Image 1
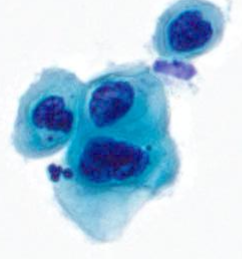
Cervical Pap test under the microscope.
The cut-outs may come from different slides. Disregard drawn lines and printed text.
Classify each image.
HSIL. Category: epithelial cell abnormality, squamous.
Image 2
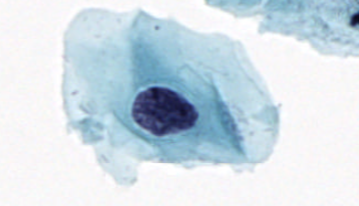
Atypical squamous cells of undetermined significance (ASC-US). Category: epithelial cell abnormality, squamous.
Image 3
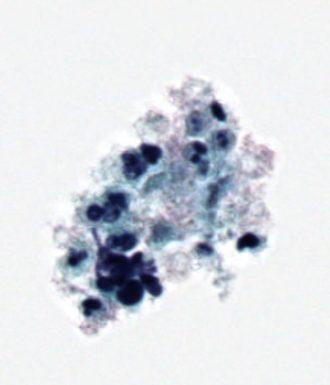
This shows polymorphonuclear neutrophil(s).